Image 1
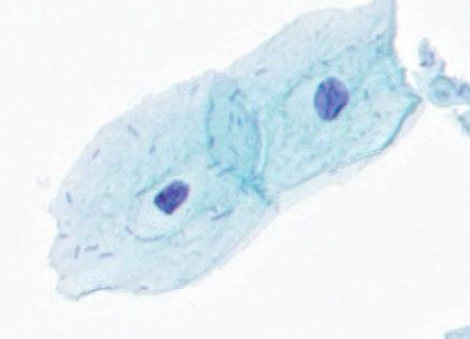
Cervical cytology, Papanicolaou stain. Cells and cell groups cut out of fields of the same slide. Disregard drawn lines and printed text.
{"finding": "intermediate squamous cell(s)", "category": "normal cellular component"}
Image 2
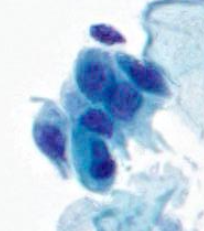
{"finding": "squamous metaplasia", "category": "non-neoplastic finding"}
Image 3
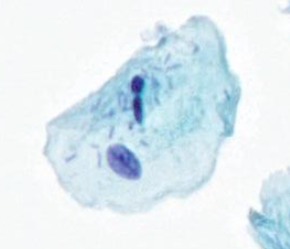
{"finding": "intermediate squamous cell(s)", "category": "normal cellular component"}